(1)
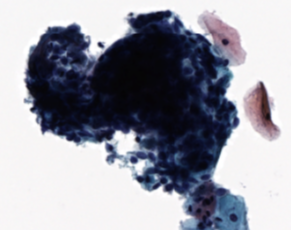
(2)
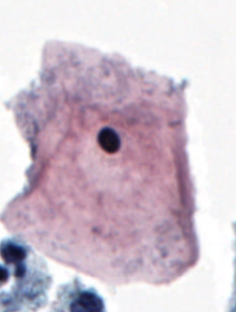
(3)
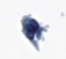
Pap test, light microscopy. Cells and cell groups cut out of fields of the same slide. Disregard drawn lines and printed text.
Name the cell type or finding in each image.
Image 1: endocervical cell(s)
Image 2: superficial squamous cell(s)
Image 3: endocervical cell(s)